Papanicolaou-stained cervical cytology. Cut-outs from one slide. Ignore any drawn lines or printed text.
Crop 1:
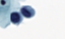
Read as atypical squamous cells, cannot exclude HSIL (ASC-H).
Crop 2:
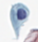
This shows ASC-US.
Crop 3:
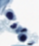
The finding here is atypical squamous cells, cannot exclude HSIL (ASC-H).
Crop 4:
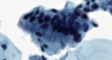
Endocervical glandular cell(s). Category: normal cellular component.
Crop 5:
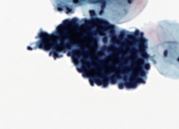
Interpretation: endocervical glandular cell(s).